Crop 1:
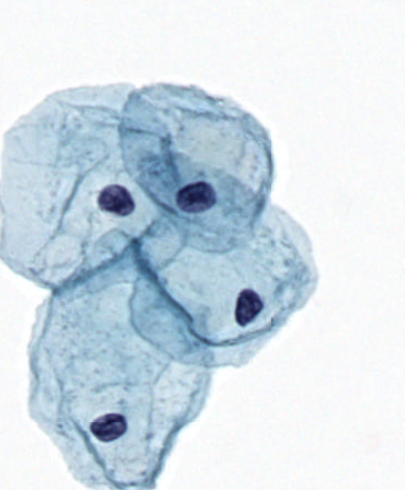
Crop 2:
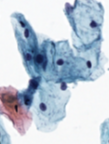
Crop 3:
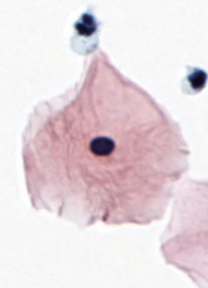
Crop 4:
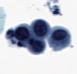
Cervical cytology, Papanicolaou stain.
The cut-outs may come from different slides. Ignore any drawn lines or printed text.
Crop 1: intermediate squamous cell(s)
Crop 2: intermediate squamous cell(s)
Crop 3: superficial squamous cell(s)
Crop 4: high-grade squamous intraepithelial lesion (HSIL)